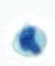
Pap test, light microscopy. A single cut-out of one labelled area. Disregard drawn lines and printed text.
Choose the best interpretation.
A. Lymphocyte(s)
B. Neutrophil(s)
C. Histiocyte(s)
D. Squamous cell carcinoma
B. Neutrophil(s)